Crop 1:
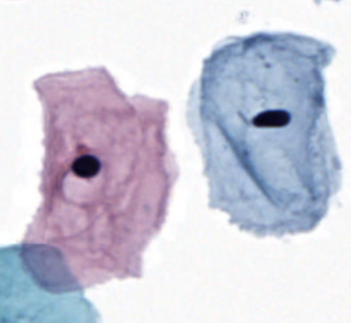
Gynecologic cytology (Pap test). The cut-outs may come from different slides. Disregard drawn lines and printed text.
This shows superficial squamous cell(s).
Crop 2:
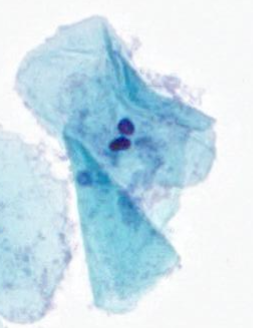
Superficial squamous cell(s).